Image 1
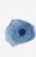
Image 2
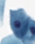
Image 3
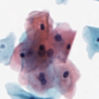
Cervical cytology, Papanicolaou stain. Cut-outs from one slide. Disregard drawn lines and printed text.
{"image_1": "squamous metaplasia", "image_2": "squamous metaplasia", "image_3": "squamous cell(s) with repair"}